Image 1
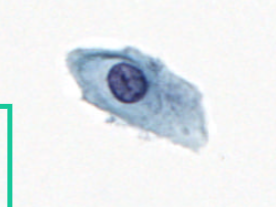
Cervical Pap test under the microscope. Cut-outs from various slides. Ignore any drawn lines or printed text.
Finding: ASC-US
Category: epithelial cell abnormality, squamous
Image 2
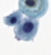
Finding: parabasal cell(s)
Category: normal cellular component